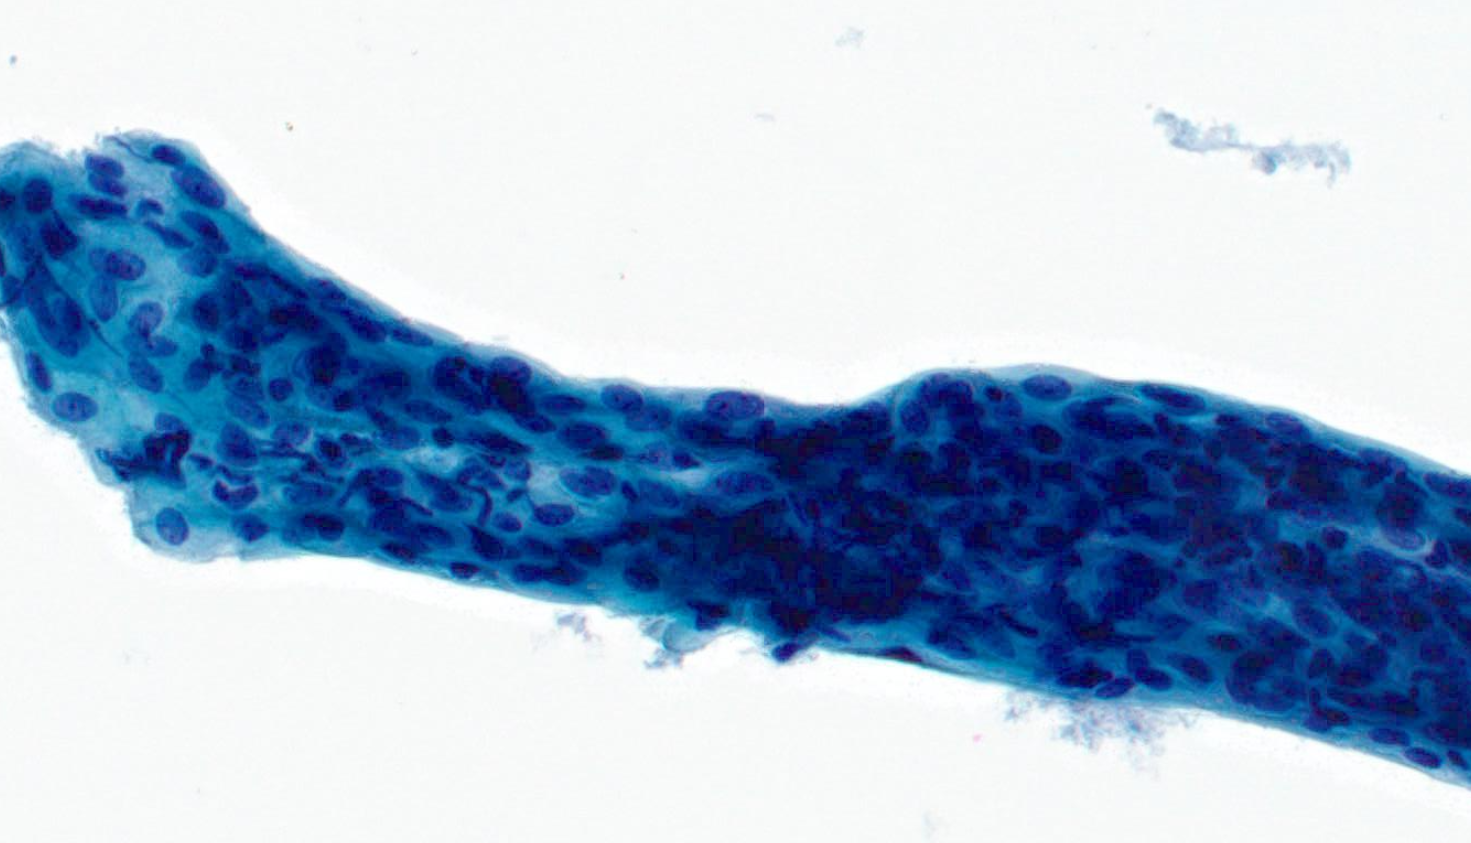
Gynecologic cytology (Pap test).
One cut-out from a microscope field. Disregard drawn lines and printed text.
Parabasal cell(s).